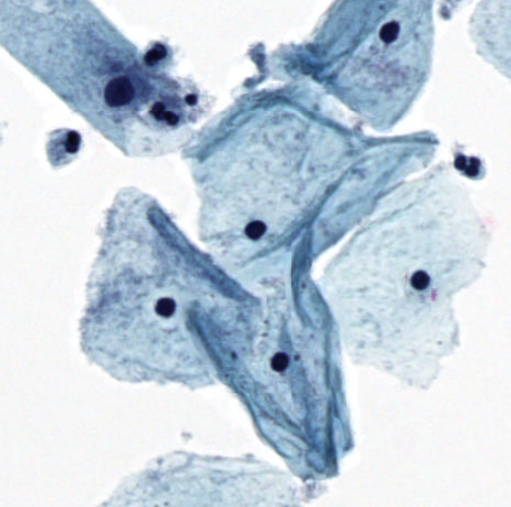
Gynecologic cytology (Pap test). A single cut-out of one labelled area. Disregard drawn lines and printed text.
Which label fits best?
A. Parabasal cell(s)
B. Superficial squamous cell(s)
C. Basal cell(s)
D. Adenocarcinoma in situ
B. Superficial squamous cell(s)